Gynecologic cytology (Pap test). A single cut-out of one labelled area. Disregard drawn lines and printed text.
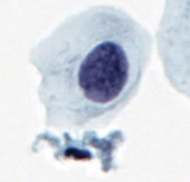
Finding: HSIL
Category: epithelial cell abnormality, squamous